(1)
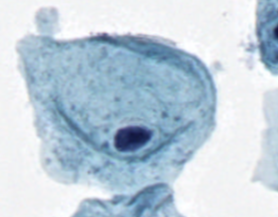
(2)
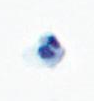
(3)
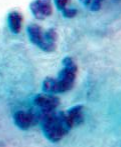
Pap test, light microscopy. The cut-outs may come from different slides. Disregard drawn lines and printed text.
Image 1: intermediate squamous cell(s)
Image 2: neutrophil(s)
Image 3: neutrophil(s)